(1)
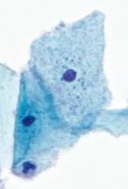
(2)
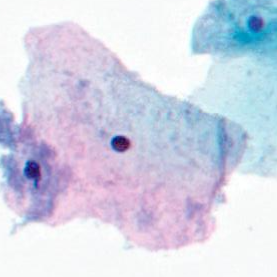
Cervical Pap test under the microscope.
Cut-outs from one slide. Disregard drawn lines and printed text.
Image 1: intermediate squamous cell(s)
Image 2: superficial squamous cell(s)